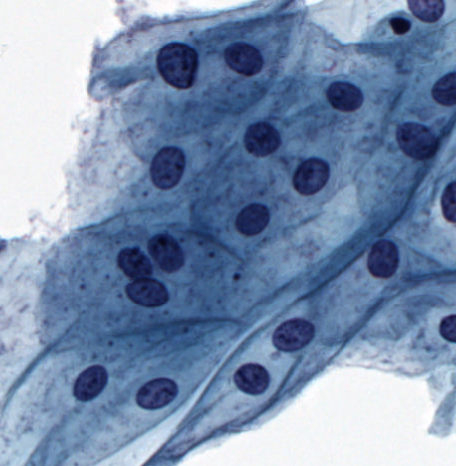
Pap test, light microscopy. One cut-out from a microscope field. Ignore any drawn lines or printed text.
Interpretation: intermediate squamous cell(s).